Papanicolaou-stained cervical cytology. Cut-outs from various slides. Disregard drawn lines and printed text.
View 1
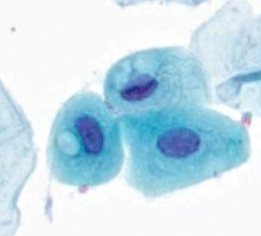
Interpretation: squamous metaplasia.
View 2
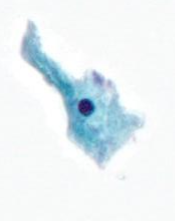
Interpretation: superficial squamous cell(s).
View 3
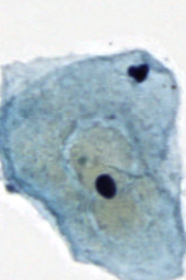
The finding here is superficial squamous cell(s).